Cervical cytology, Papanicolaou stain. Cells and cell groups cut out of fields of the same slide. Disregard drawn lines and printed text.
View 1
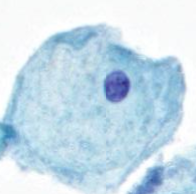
Finding: intermediate squamous cell(s)
Category: normal cellular component
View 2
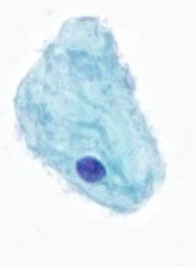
Finding: intermediate squamous cell(s)
Category: normal cellular component
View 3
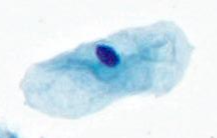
Finding: superficial squamous cell(s)
Category: normal cellular component
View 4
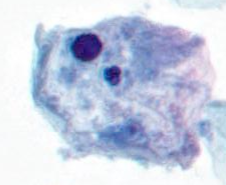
Finding: shift in flora suggestive of bacterial vaginosis
Category: organism
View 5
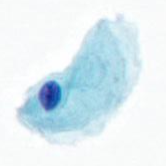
Finding: intermediate squamous cell(s)
Category: normal cellular component
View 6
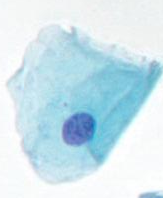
Finding: intermediate squamous cell(s)
Category: normal cellular component